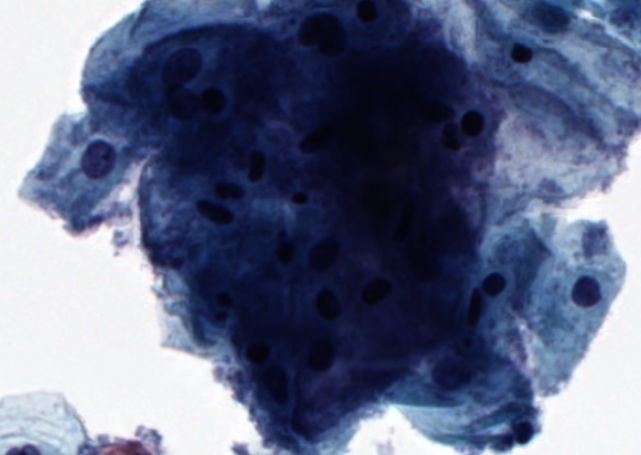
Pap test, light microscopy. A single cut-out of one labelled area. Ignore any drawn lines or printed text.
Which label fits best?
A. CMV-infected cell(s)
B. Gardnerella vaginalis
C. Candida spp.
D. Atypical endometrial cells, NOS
B. Gardnerella vaginalis